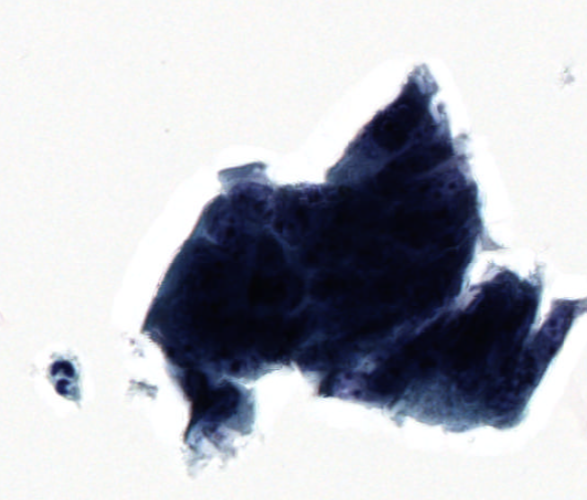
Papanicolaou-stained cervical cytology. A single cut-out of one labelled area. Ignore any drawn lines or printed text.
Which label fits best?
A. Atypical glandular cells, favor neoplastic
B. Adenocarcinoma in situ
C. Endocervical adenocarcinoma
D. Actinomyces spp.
A. Atypical glandular cells, favor neoplastic